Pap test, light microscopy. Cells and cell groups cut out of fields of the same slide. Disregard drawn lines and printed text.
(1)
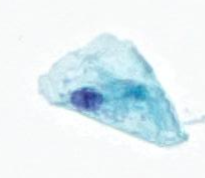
{"finding": "intermediate squamous cell(s)", "category": "normal cellular component"}
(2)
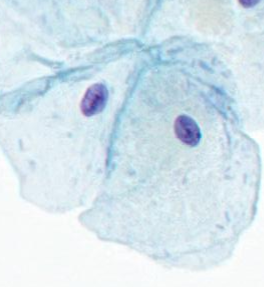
{"finding": "intermediate squamous cell(s)", "category": "normal cellular component"}
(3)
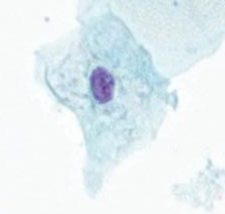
{"finding": "intermediate squamous cell(s)", "category": "normal cellular component"}
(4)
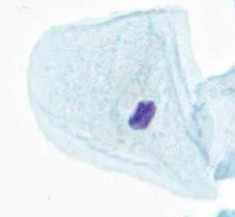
{"finding": "intermediate squamous cell(s)", "category": "normal cellular component"}
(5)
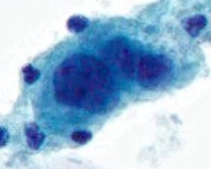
{"finding": "atypical glandular cells, favor neoplastic", "category": "epithelial cell abnormality, glandular"}
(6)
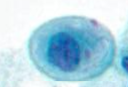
{"finding": "squamous metaplasia", "category": "non-neoplastic finding"}